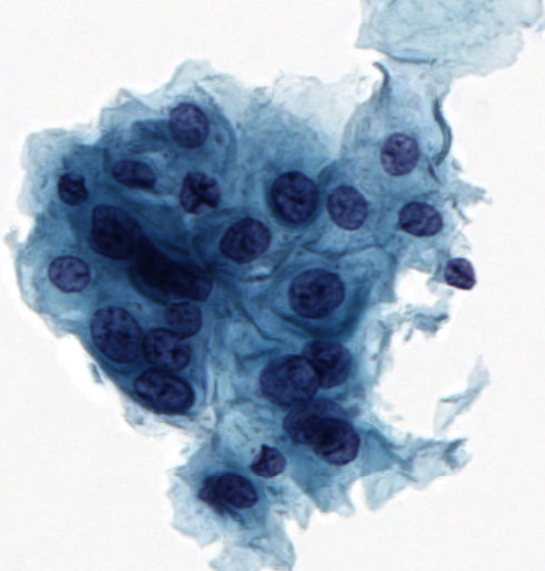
Pap test, light microscopy.
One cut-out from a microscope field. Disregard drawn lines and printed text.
Low-grade squamous intraepithelial lesion (LSIL). Category: epithelial cell abnormality, squamous.